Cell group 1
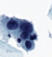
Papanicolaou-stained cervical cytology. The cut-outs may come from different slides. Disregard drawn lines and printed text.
{"finding": "HSIL", "category": "epithelial cell abnormality, squamous"}
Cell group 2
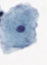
{"finding": "intermediate squamous cell(s)", "category": "normal cellular component"}
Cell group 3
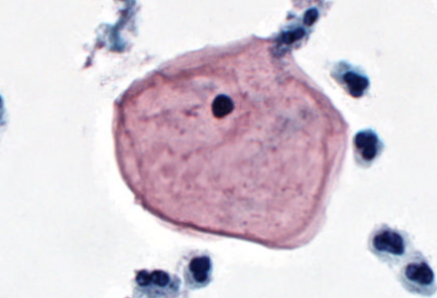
{"finding": "superficial squamous cell(s)", "category": "normal cellular component"}
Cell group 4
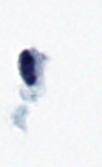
{"finding": "neutrophil(s)"}
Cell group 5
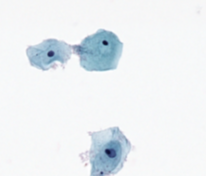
{"finding": "intermediate squamous cell(s)", "category": "normal cellular component"}
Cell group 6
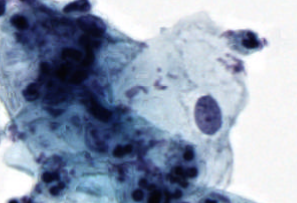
{"finding": "intermediate squamous cell(s)", "category": "normal cellular component"}